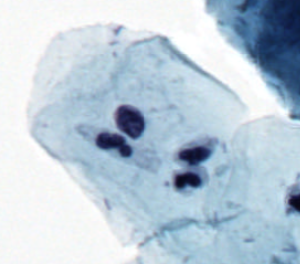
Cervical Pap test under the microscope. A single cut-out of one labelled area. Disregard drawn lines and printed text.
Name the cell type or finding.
Seen here: intermediate squamous cell(s) (category: normal cellular component).